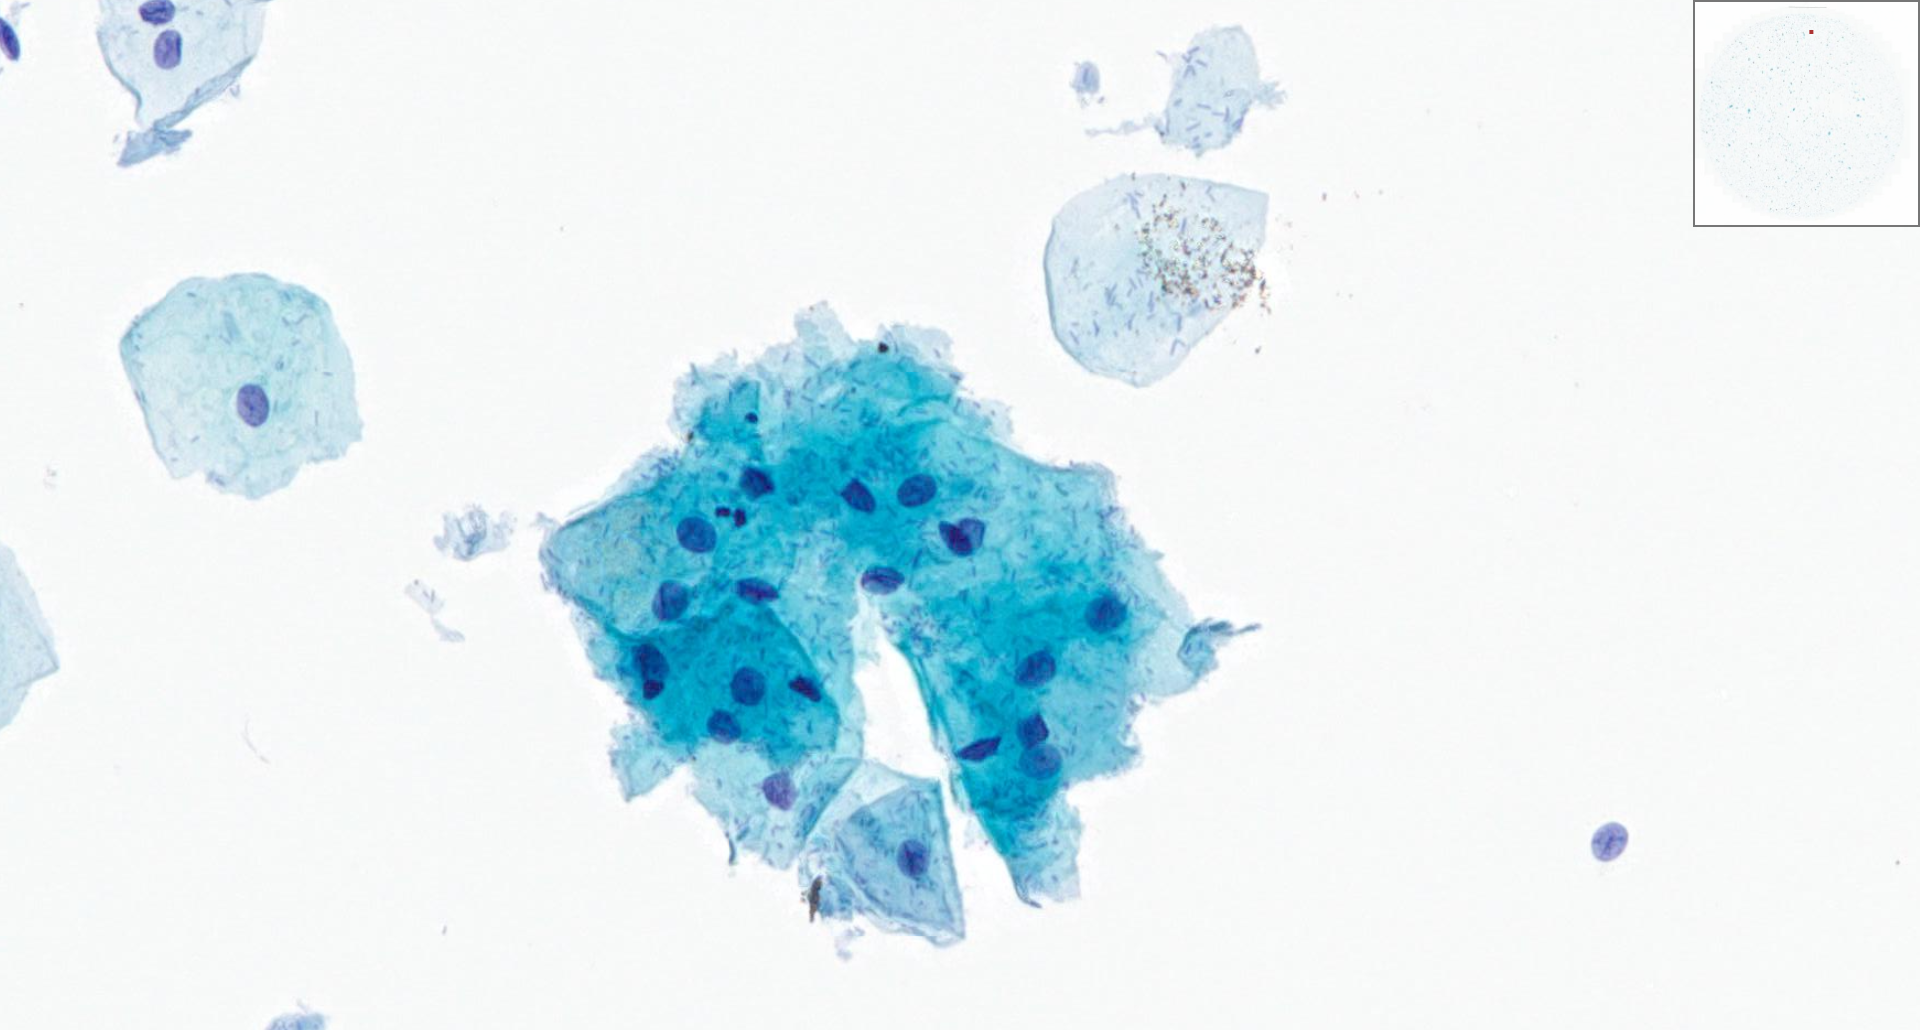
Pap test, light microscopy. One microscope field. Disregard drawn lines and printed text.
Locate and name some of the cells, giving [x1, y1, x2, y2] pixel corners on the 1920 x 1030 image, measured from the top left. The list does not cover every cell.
Intermediate squamous cell(s) at [90, 262, 420, 525]
Intermediate squamous cell(s) at [763, 752, 996, 939]
Lymphocyte(s) at [1561, 785, 1653, 889]